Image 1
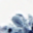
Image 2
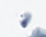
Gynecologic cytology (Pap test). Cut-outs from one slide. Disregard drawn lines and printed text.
Image 1: Trichomonas vaginalis
Image 2: Trichomonas vaginalis